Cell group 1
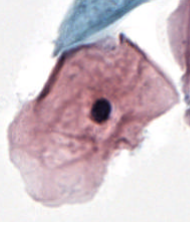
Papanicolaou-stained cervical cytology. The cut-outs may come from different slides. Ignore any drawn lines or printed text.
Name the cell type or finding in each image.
The finding here is superficial squamous cell(s).
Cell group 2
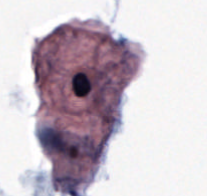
Superficial squamous cell(s).
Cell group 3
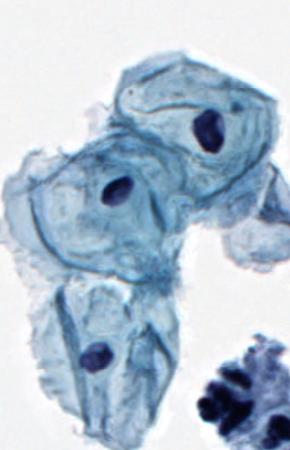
Seen here: intermediate squamous cell(s) (category: normal cellular component).
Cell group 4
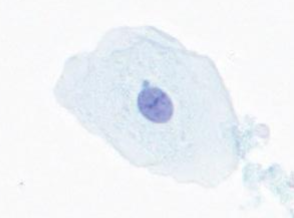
Read as intermediate squamous cell(s).